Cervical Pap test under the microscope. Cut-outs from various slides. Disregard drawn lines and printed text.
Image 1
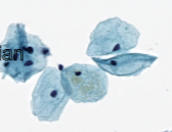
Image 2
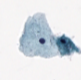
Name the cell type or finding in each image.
Image 1: intermediate squamous cell(s)
Image 2: superficial squamous cell(s)